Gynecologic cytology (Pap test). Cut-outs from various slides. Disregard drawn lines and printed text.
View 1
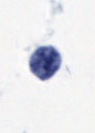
Interpretation: lymphocyte(s).
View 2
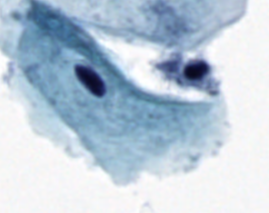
Superficial squamous cell(s). Category: normal cellular component.
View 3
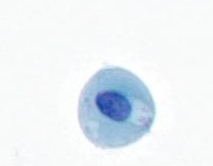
Parabasal cell(s). Category: normal cellular component.
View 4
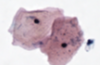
Seen here: superficial squamous cell(s) (category: normal cellular component).
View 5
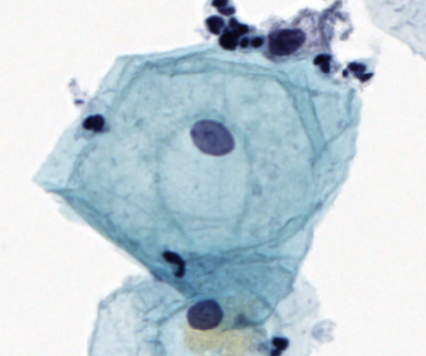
Intermediate squamous cell(s).
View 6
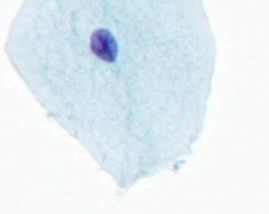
The finding here is intermediate squamous cell(s).
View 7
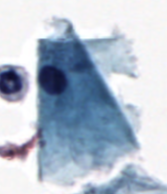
Interpretation: intermediate squamous cell(s).
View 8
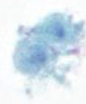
Read as Trichomonas vaginalis.